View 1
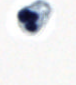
Pap test, light microscopy.
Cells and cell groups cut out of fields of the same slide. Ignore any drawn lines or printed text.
Neutrophil(s).
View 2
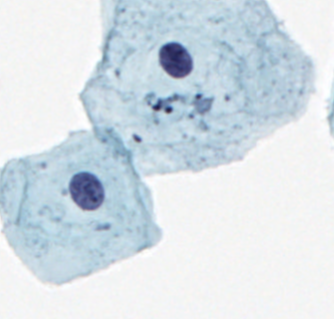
Read as intermediate squamous cell(s).
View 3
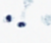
Interpretation: neutrophil(s).
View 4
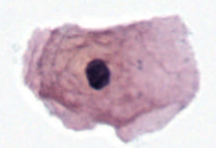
Superficial squamous cell(s). Category: normal cellular component.